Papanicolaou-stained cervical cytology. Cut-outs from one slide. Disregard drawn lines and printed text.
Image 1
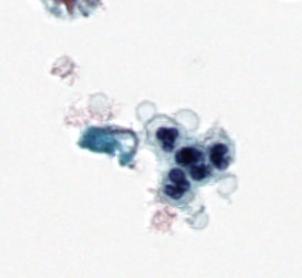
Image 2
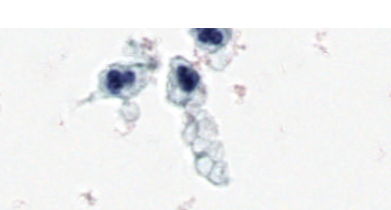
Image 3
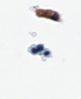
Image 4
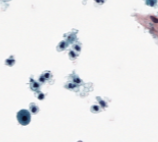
Image 1: polymorphonuclear neutrophil(s)
Image 2: polymorphonuclear neutrophil(s)
Image 3: polymorphonuclear neutrophil(s)
Image 4: polymorphonuclear neutrophil(s)